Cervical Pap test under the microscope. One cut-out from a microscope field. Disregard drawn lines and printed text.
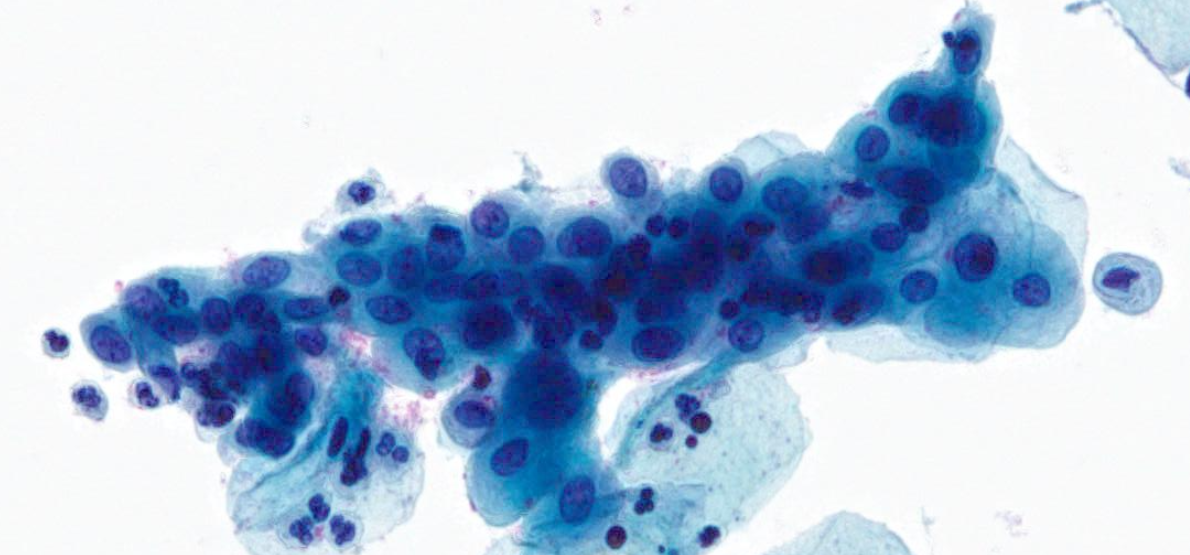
Read as squamous metaplasia.